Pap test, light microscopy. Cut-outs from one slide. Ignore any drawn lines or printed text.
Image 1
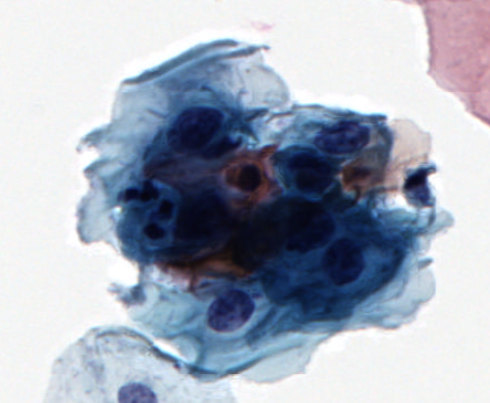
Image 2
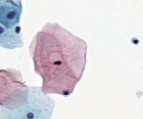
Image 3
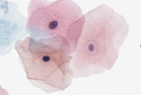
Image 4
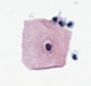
Image 1: LSIL
Image 2: superficial squamous cell(s)
Image 3: superficial squamous cell(s)
Image 4: superficial squamous cell(s)